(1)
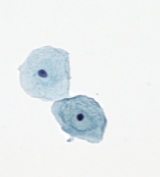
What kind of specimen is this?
Cervical Pap test under the microscope.
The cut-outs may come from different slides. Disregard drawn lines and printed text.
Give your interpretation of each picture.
Read as intermediate squamous cell(s).
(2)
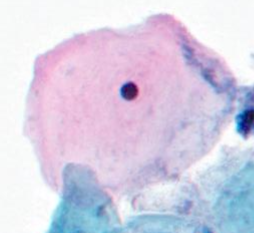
This shows superficial squamous cell(s).
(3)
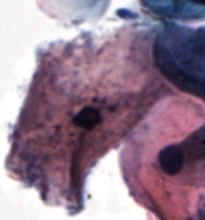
Superficial squamous cell(s).
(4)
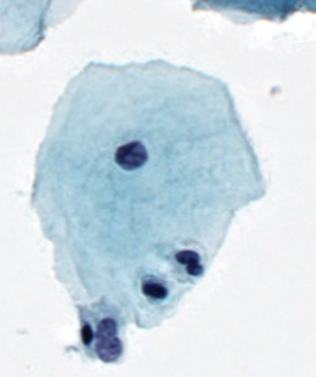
Interpretation: superficial squamous cell(s).
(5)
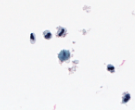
Read as Trichomonas vaginalis.
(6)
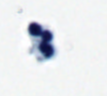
Read as polymorphonuclear neutrophil(s).